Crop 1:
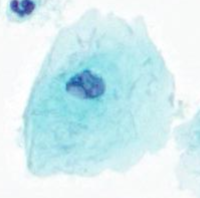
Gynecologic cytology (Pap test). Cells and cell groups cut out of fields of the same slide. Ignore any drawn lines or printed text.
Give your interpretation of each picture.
Intermediate squamous cell(s). Category: normal cellular component.
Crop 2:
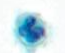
Polymorphonuclear neutrophil(s).
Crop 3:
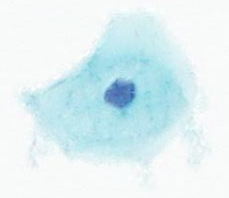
Interpretation: intermediate squamous cell(s).
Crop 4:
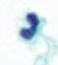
This shows polymorphonuclear neutrophil(s).